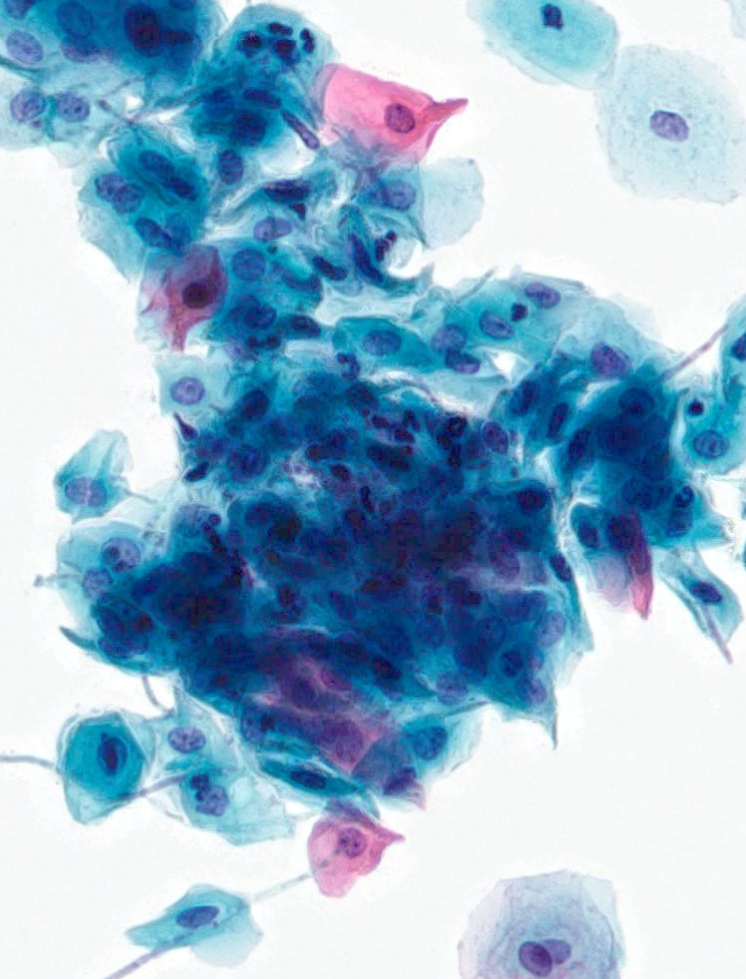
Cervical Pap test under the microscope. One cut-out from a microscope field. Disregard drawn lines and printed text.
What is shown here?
The finding here is fungal organisms morphologically consistent with Candida spp.